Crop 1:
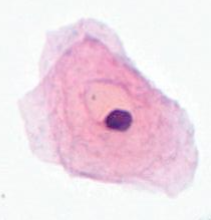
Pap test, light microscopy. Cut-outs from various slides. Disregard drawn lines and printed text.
Superficial squamous cell(s).
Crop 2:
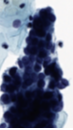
The finding here is ASC-H.